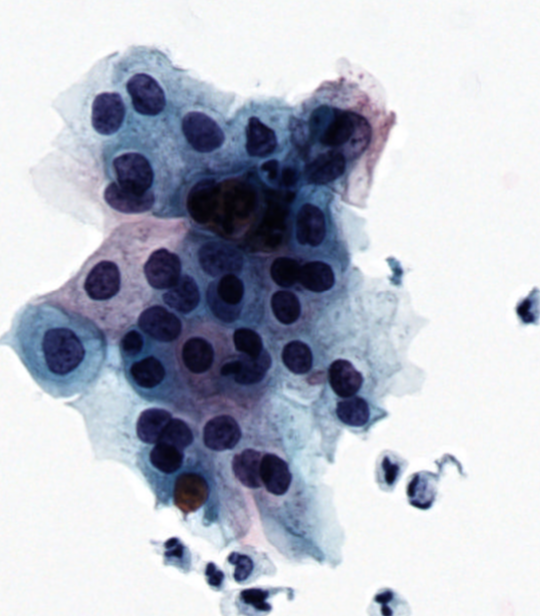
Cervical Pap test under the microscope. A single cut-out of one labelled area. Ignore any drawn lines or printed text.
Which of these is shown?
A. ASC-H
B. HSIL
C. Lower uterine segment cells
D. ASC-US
B. HSIL